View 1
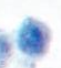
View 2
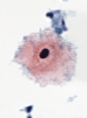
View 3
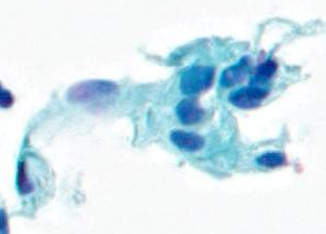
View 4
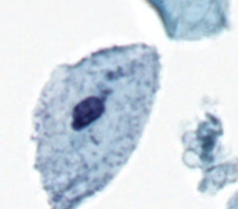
Pap test, light microscopy.
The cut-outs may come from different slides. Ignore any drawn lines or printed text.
View 1: Trichomonas vaginalis
View 2: Gardnerella vaginalis (shift in flora suggestive of bacterial vaginosis)
View 3: squamous metaplasia
View 4: intermediate squamous cell(s)